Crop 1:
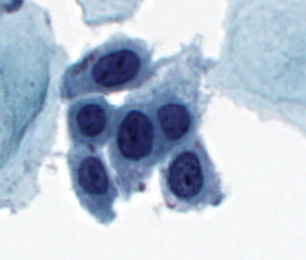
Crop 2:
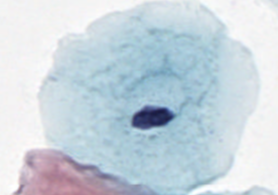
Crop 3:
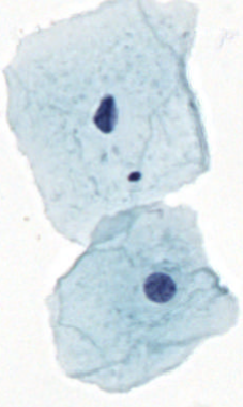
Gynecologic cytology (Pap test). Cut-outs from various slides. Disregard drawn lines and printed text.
{"crop_1": "squamous metaplasia", "crop_2": "superficial squamous cell(s)", "crop_3": "superficial squamous cell(s)"}